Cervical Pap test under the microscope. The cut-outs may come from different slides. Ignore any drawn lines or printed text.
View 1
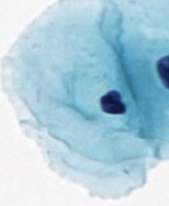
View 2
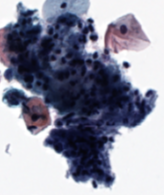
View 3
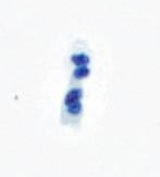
View 1: superficial squamous cell(s)
View 2: endocervical glandular cell(s)
View 3: polymorphonuclear neutrophil(s)